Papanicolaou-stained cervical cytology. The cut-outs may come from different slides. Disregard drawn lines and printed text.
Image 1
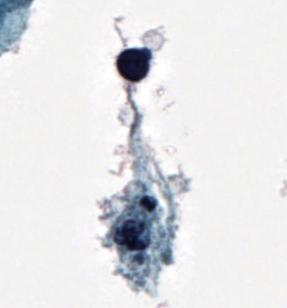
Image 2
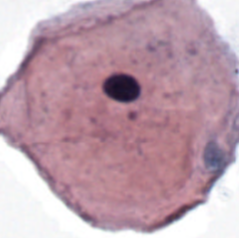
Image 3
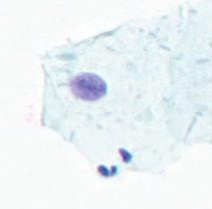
Image 1: atypical glandular cells, NOS
Image 2: superficial squamous cell(s)
Image 3: intermediate squamous cell(s)